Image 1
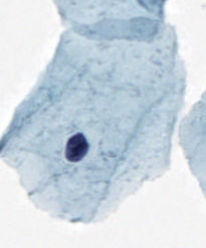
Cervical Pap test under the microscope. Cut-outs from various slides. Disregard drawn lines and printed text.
This shows intermediate squamous cell(s).
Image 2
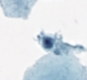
Seen here: Trichomonas vaginalis (category: organism).
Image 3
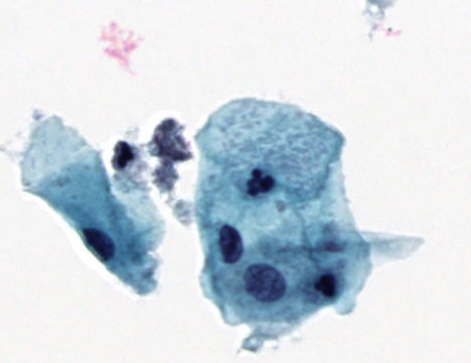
This shows intermediate squamous cell(s).